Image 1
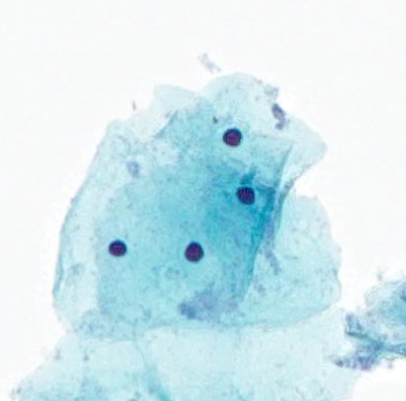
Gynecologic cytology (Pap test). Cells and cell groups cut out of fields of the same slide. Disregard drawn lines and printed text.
Superficial squamous cell(s). Category: normal cellular component.
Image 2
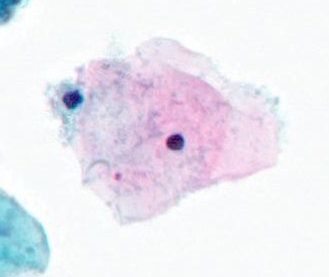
This shows superficial squamous cell(s).
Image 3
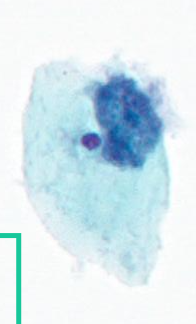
This shows superficial squamous cell(s).
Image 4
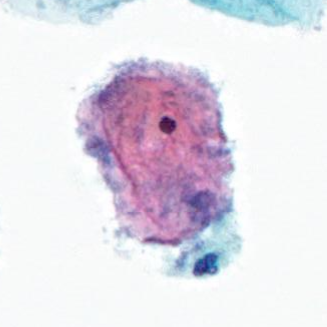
Seen here: Gardnerella vaginalis (shift in flora suggestive of bacterial vaginosis) (category: organism).
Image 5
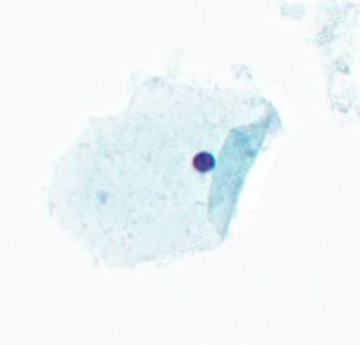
Superficial squamous cell(s).
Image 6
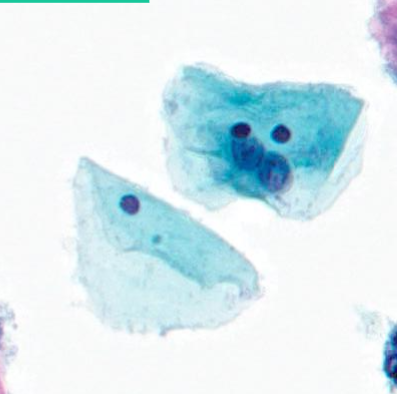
Seen here: superficial squamous cell(s) (category: normal cellular component).
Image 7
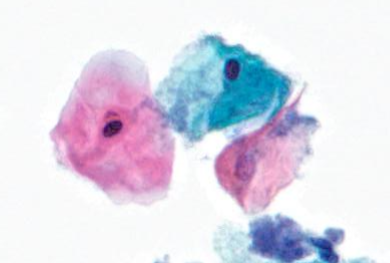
Read as superficial squamous cell(s).
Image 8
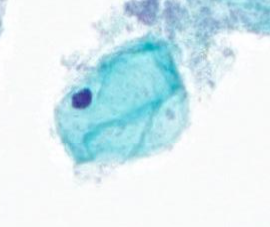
Superficial squamous cell(s). Category: normal cellular component.